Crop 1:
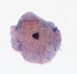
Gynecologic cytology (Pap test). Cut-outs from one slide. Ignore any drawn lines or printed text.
Read as superficial squamous cell(s).
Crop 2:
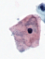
Seen here: superficial squamous cell(s) (category: normal cellular component).
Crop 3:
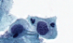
Seen here: high-grade squamous intraepithelial lesion (HSIL) (category: epithelial cell abnormality, squamous).